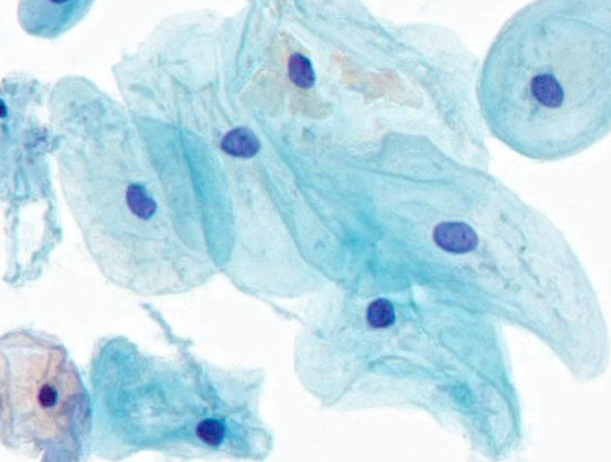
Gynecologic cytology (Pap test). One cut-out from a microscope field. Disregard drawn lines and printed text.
Seen here: intermediate squamous cell(s) (category: normal cellular component).